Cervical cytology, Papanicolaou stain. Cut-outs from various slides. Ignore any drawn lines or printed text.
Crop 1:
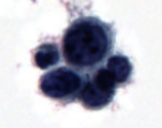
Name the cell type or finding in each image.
Read as endocervical cells with repair.
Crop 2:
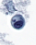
Read as low-grade squamous intraepithelial lesion (LSIL).
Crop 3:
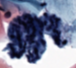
This shows endocervical glandular cell(s).
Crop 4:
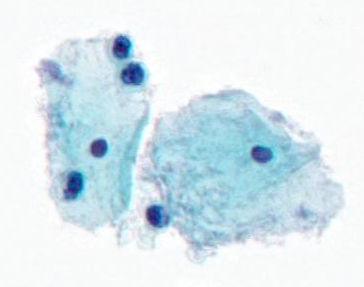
Interpretation: superficial squamous cell(s).
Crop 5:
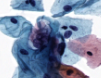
Interpretation: low-grade squamous intraepithelial lesion (LSIL).